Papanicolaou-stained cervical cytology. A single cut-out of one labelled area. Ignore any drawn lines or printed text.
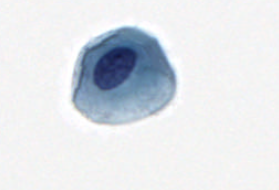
Seen here: squamous metaplasia (category: non-neoplastic finding).